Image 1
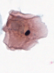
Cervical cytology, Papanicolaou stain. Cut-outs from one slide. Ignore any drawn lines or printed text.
Finding: superficial squamous cell(s)
Category: normal cellular component
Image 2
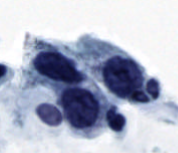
Finding: HSIL
Category: epithelial cell abnormality, squamous
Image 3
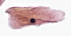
Finding: superficial squamous cell(s)
Category: normal cellular component
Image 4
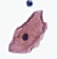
Finding: superficial squamous cell(s)
Category: normal cellular component
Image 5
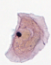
Finding: superficial squamous cell(s)
Category: normal cellular component